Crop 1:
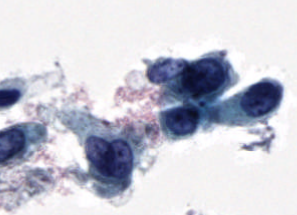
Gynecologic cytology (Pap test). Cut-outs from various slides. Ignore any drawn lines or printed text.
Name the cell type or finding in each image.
This shows squamous cell carcinoma.
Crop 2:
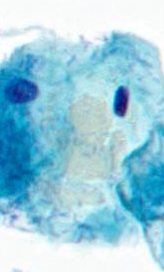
Interpretation: superficial squamous cell(s).
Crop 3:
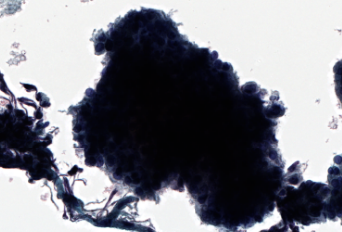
Low-grade squamous intraepithelial lesion (LSIL).
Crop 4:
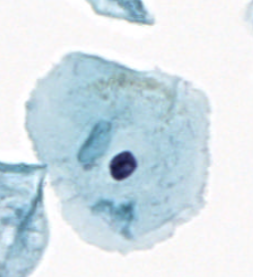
Superficial squamous cell(s).
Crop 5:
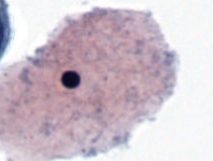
Interpretation: superficial squamous cell(s).
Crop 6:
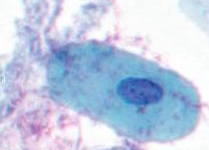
Squamous metaplasia. Category: non-neoplastic finding.
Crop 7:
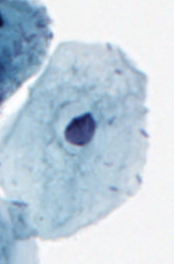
Intermediate squamous cell(s). Category: normal cellular component.
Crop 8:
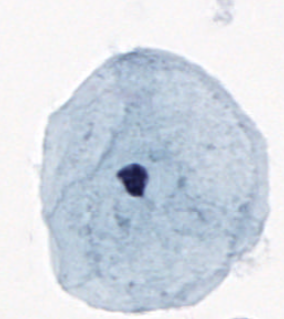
Interpretation: superficial squamous cell(s).